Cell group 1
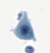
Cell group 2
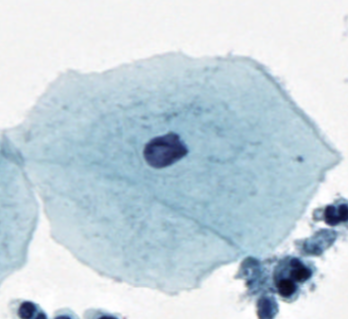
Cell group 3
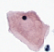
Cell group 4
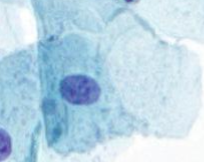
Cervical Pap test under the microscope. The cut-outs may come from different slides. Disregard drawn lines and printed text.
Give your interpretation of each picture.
Cell group 1: squamous metaplasia
Cell group 2: intermediate squamous cell(s)
Cell group 3: superficial squamous cell(s)
Cell group 4: intermediate squamous cell(s)